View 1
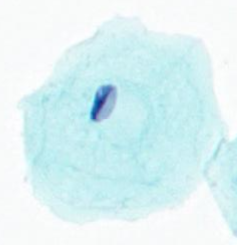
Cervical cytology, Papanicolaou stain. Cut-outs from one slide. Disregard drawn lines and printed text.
Interpretation: intermediate squamous cell(s).
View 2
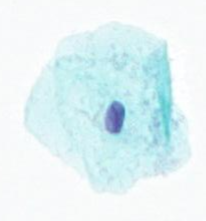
Interpretation: intermediate squamous cell(s).
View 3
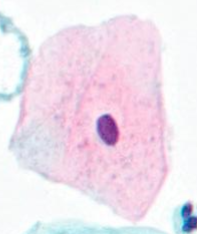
The finding here is superficial squamous cell(s).